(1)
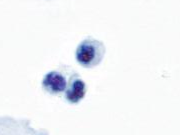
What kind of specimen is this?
Papanicolaou-stained cervical cytology.
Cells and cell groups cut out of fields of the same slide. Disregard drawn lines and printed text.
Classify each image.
The finding here is polymorphonuclear neutrophil(s).
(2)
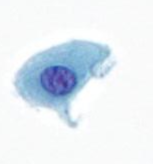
Parabasal cell(s). Category: normal cellular component.
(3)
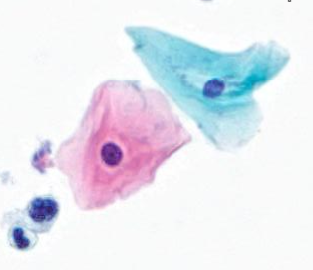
Squamous cell(s) with a perinuclear halo.
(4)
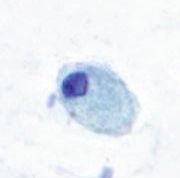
This shows histiocyte(s).
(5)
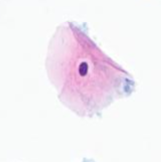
Seen here: superficial squamous cell(s) (category: normal cellular component).